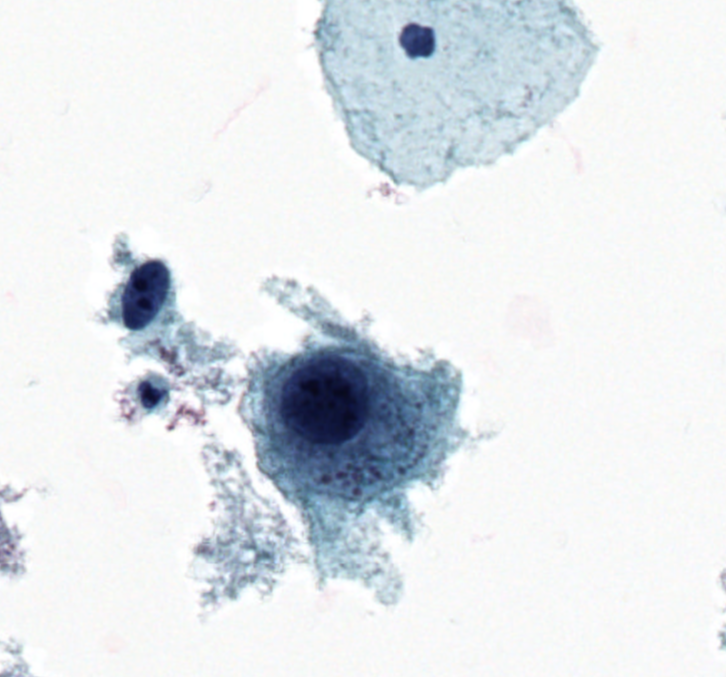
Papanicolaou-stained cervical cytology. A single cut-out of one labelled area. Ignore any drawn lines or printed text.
Read as atypical endocervical cells, NOS.